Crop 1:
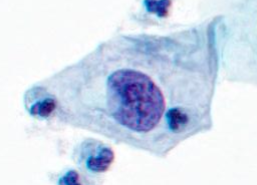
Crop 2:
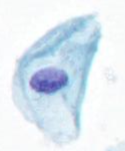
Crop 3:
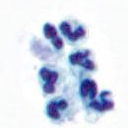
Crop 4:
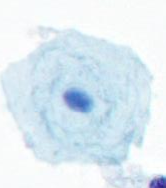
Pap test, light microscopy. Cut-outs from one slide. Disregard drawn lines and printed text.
{"crop_1": "LSIL", "crop_2": "ASC-US", "crop_3": "neutrophil(s)", "crop_4": "intermediate squamous cell(s)"}